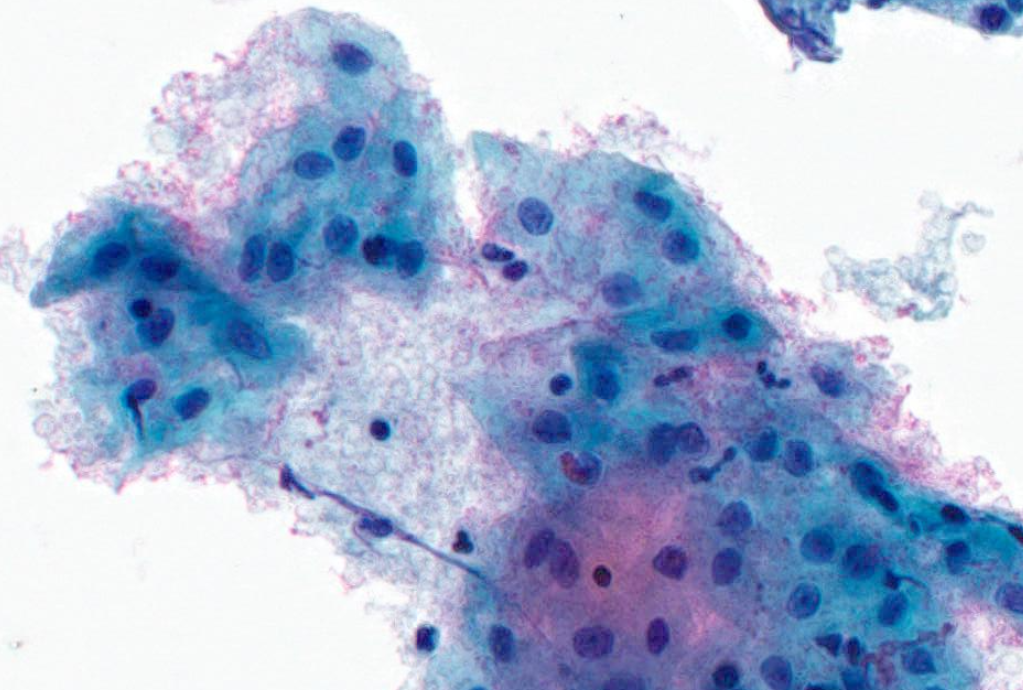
Cervical Pap test under the microscope.
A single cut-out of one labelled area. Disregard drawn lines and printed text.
This shows intermediate squamous cell(s).